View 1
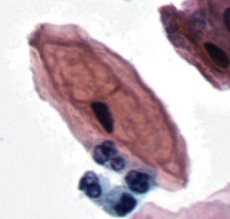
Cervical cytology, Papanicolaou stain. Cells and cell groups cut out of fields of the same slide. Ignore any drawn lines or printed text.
The finding here is superficial squamous cell(s).
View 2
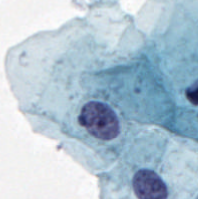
Intermediate squamous cell(s). Category: normal cellular component.
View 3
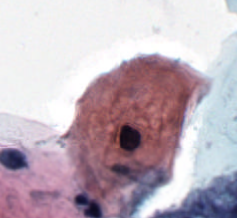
The finding here is superficial squamous cell(s).
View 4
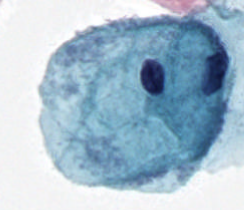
This shows intermediate squamous cell(s).
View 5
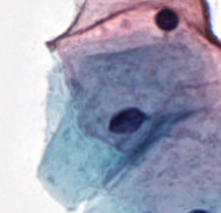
Interpretation: intermediate squamous cell(s).
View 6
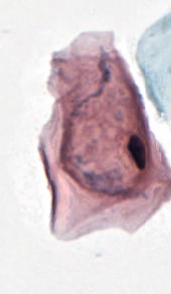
The finding here is superficial squamous cell(s).